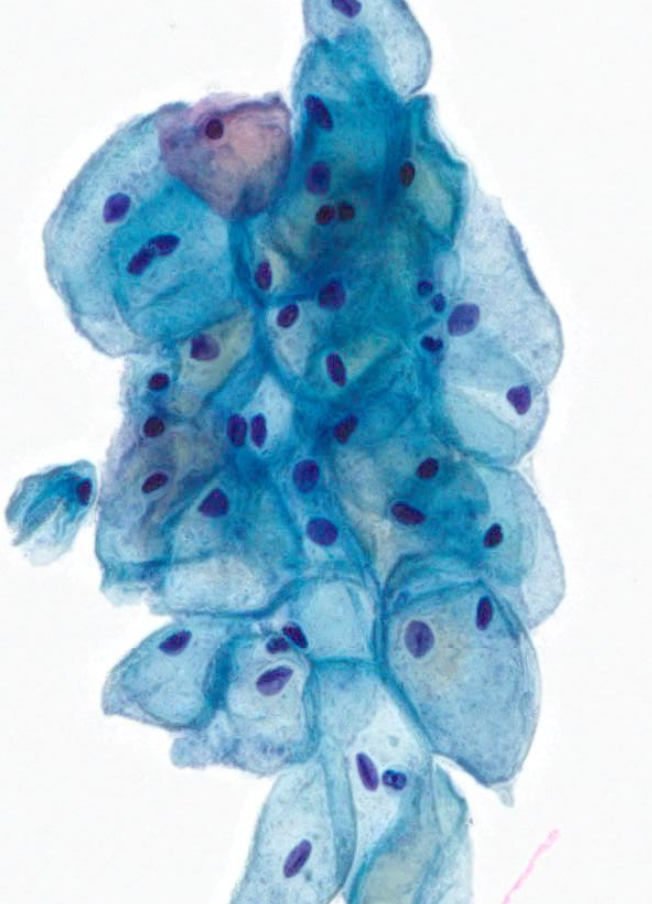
Cervical Pap test under the microscope.
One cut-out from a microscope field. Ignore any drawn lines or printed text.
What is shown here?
The finding here is intermediate squamous cell(s).